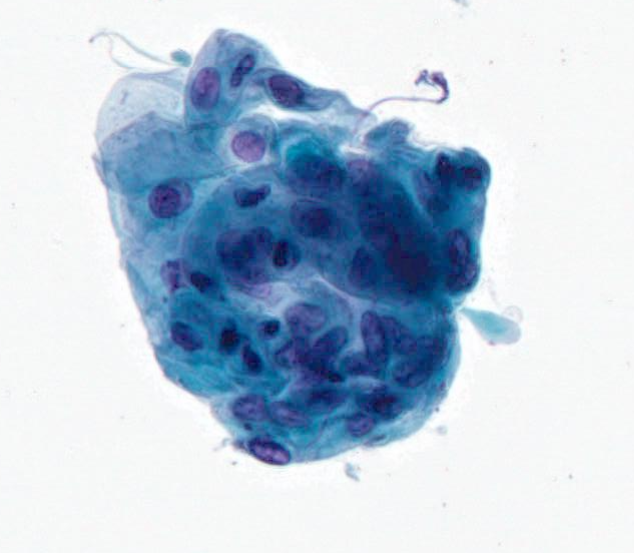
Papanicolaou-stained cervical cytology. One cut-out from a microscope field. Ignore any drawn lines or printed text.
Interpretation: squamous metaplasia.